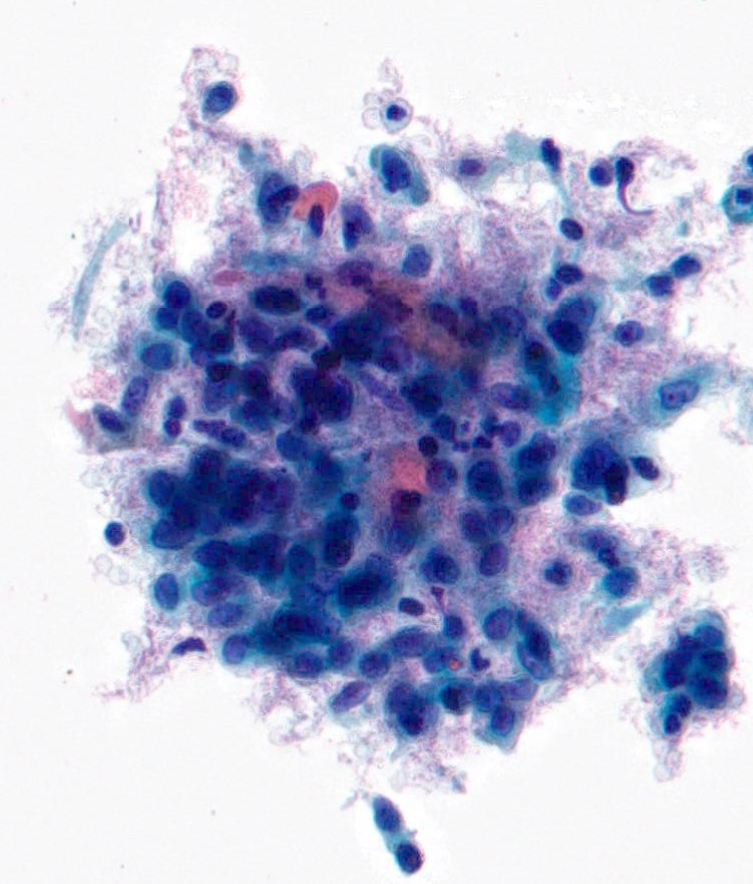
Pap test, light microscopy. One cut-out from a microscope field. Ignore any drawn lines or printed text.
Interpretation: squamous cell carcinoma (SCC).